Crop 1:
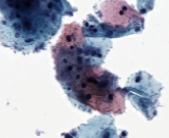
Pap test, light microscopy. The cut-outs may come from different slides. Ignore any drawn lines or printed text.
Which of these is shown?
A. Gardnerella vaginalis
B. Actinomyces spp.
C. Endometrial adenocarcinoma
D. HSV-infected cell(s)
A. Gardnerella vaginalis
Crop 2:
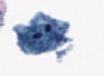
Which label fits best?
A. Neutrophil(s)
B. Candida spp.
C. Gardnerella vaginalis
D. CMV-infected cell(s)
C. Gardnerella vaginalis
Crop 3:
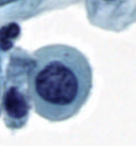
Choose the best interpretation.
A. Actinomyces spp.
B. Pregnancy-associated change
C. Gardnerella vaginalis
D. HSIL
D. HSIL